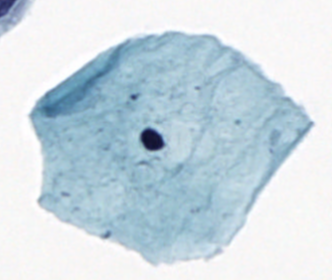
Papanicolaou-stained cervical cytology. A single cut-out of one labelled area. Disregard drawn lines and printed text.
Seen here: superficial squamous cell(s) (category: normal cellular component).